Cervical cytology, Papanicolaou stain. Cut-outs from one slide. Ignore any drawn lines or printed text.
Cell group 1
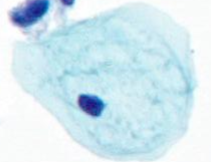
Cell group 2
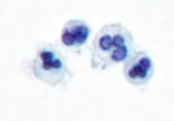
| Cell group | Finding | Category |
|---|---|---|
| 1 | intermediate squamous cell(s) | normal cellular component |
| 2 | neutrophil(s) | - |